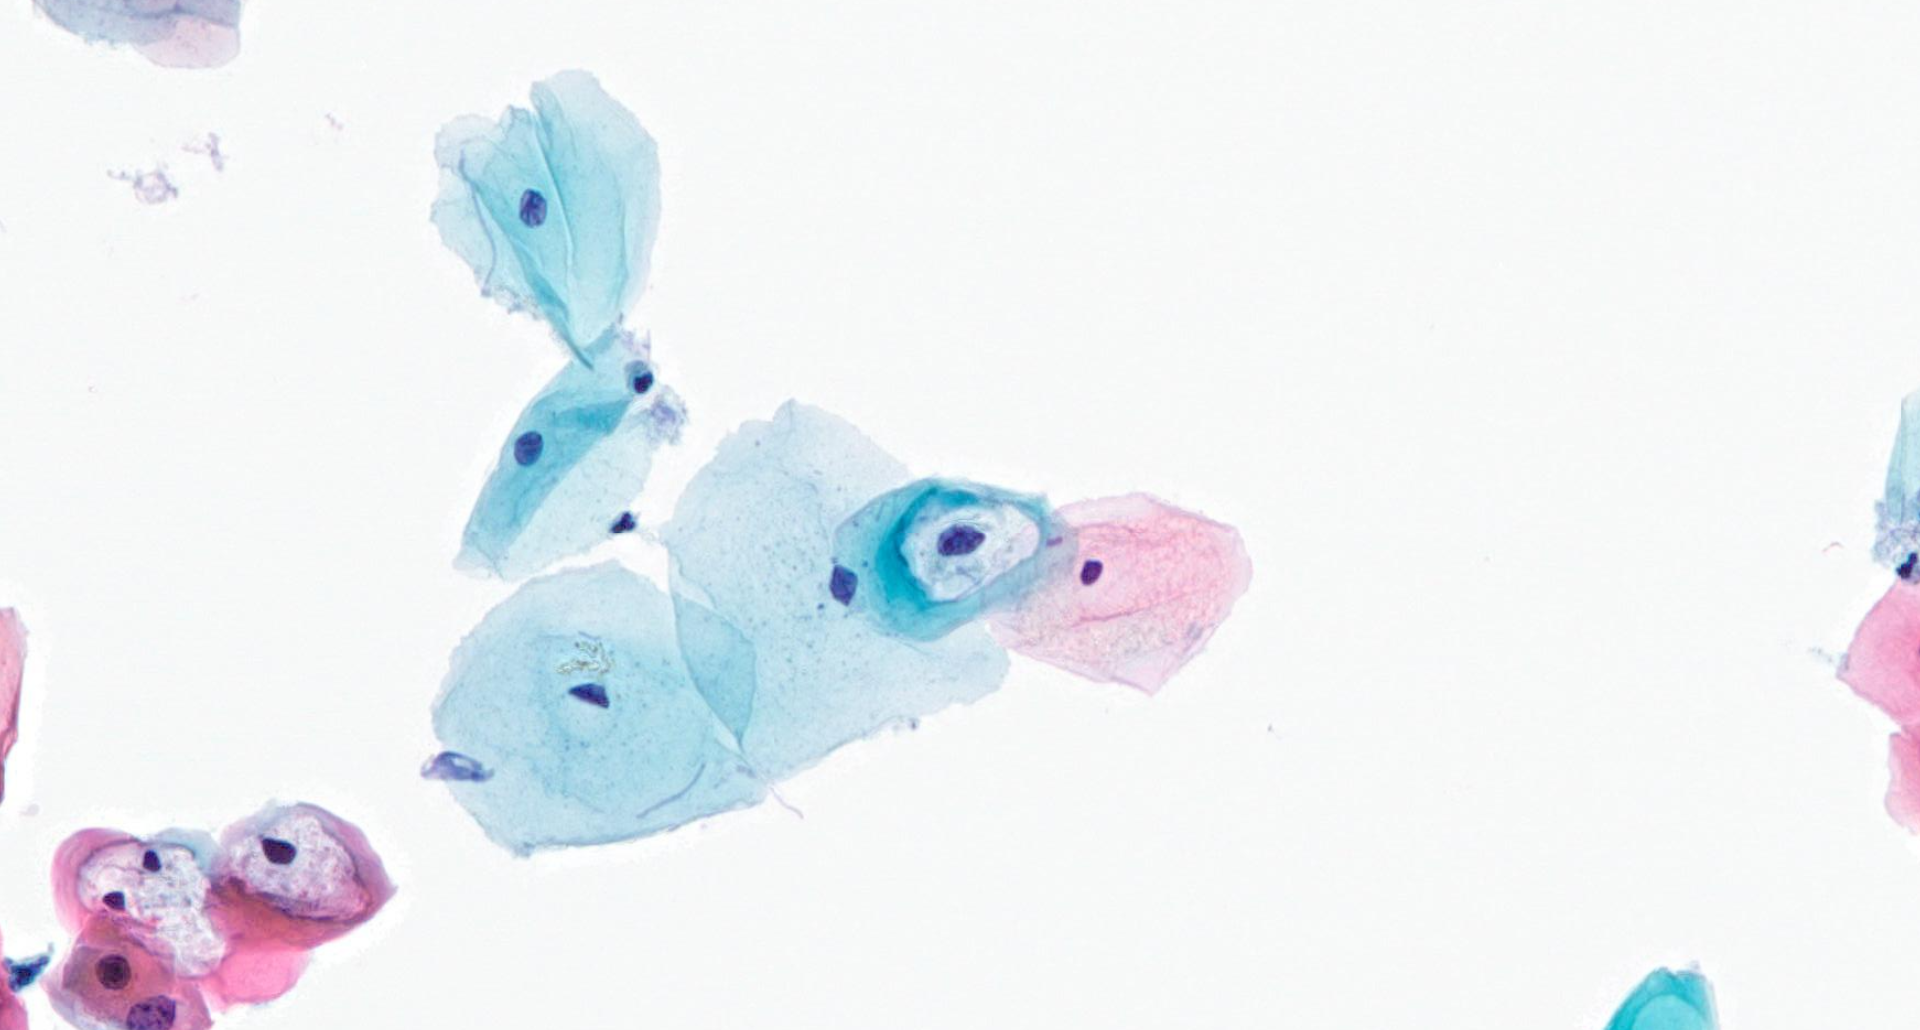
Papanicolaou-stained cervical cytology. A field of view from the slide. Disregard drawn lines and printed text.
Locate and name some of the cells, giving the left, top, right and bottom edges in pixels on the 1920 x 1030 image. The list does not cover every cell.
1. Low-grade squamous intraepithelial lesion (LSIL): left=55, top=762, right=389, bottom=1000
2. Low-grade squamous intraepithelial lesion (LSIL): left=822, top=451, right=1077, bottom=662